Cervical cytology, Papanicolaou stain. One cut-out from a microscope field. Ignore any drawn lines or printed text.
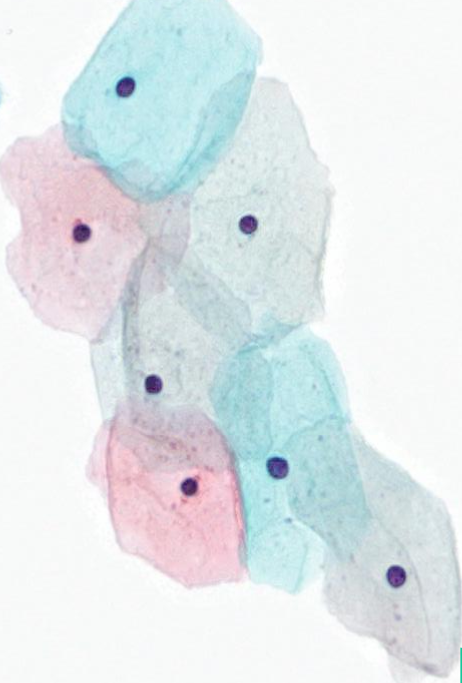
{"finding": "superficial squamous cell(s)", "category": "normal cellular component"}